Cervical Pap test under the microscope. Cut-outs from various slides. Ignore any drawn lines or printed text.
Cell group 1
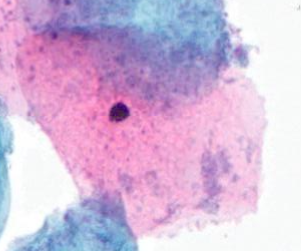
{"finding": "Gardnerella vaginalis", "category": "organism"}
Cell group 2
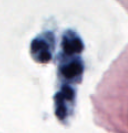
{"finding": "neutrophil(s)"}
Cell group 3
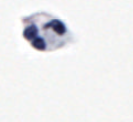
{"finding": "neutrophil(s)"}
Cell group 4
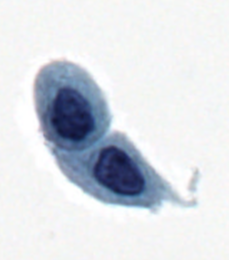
{"finding": "ASC-H", "category": "epithelial cell abnormality, squamous"}
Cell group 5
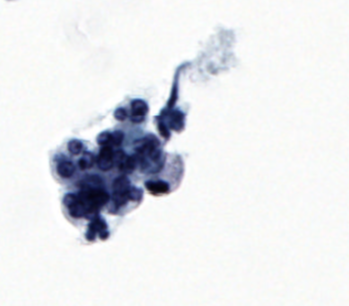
{"finding": "neutrophil(s)"}
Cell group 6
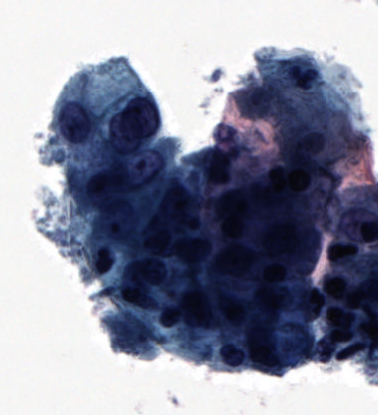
{"finding": "ASC-US", "category": "epithelial cell abnormality, squamous"}